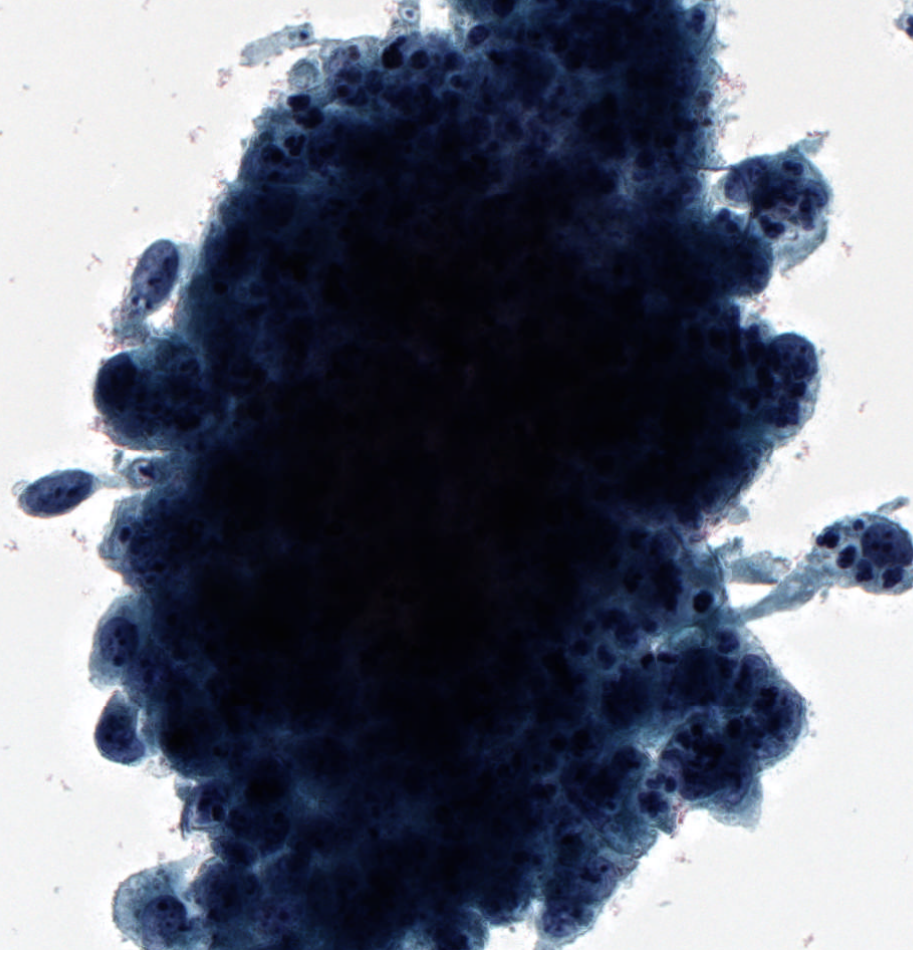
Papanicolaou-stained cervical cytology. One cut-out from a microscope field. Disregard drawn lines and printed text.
HSIL.